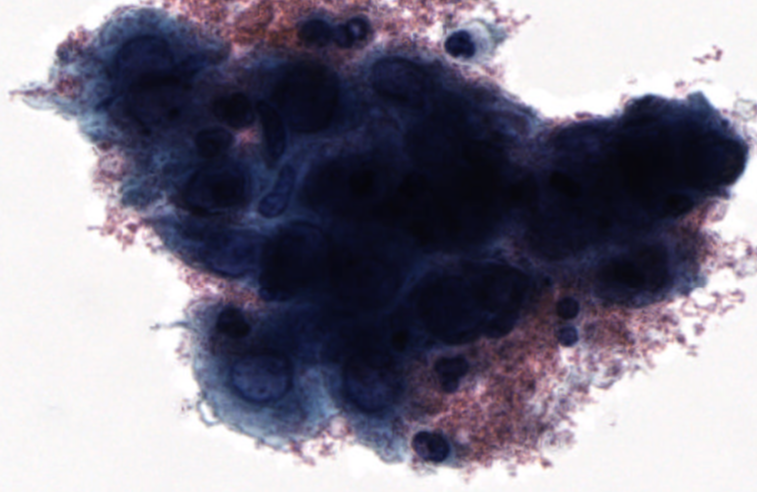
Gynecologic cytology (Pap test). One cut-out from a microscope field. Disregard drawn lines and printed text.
Cell(s) infected with herpes simplex virus (HSV).